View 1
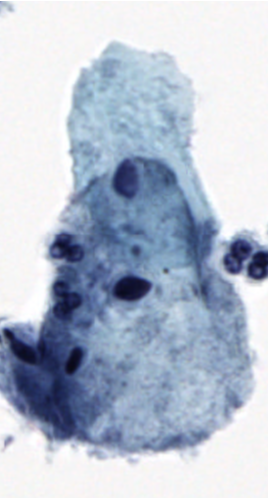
Papanicolaou-stained cervical cytology.
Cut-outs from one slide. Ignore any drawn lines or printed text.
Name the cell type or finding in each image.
The finding here is Gardnerella vaginalis (shift in flora suggestive of bacterial vaginosis).
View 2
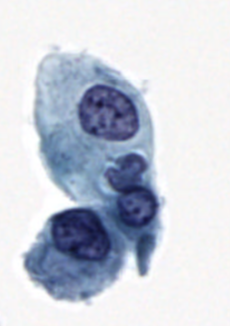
Interpretation: atypical squamous cells, cannot exclude HSIL (ASC-H).
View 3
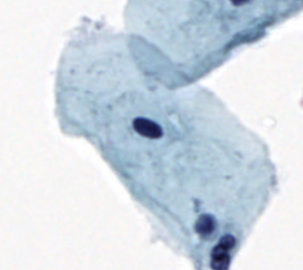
Seen here: superficial squamous cell(s) (category: normal cellular component).
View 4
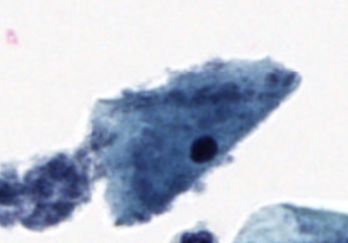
This shows Gardnerella vaginalis (shift in flora suggestive of bacterial vaginosis).
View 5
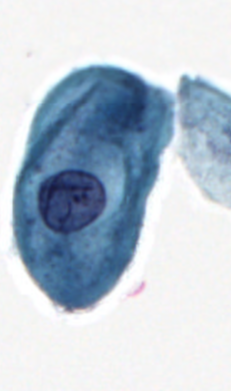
Seen here: squamous metaplasia (category: non-neoplastic finding).
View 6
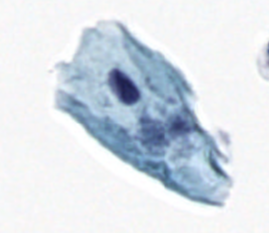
The finding here is intermediate squamous cell(s).
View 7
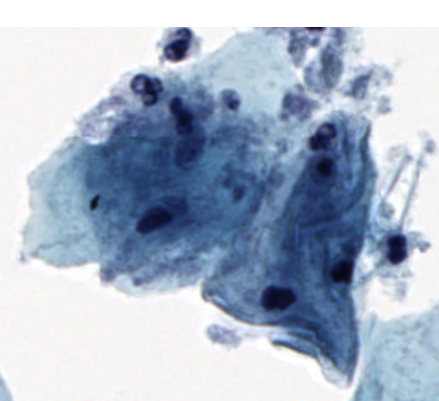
The finding here is superficial squamous cell(s).
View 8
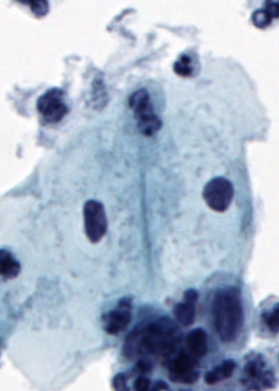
Intermediate squamous cell(s). Category: normal cellular component.